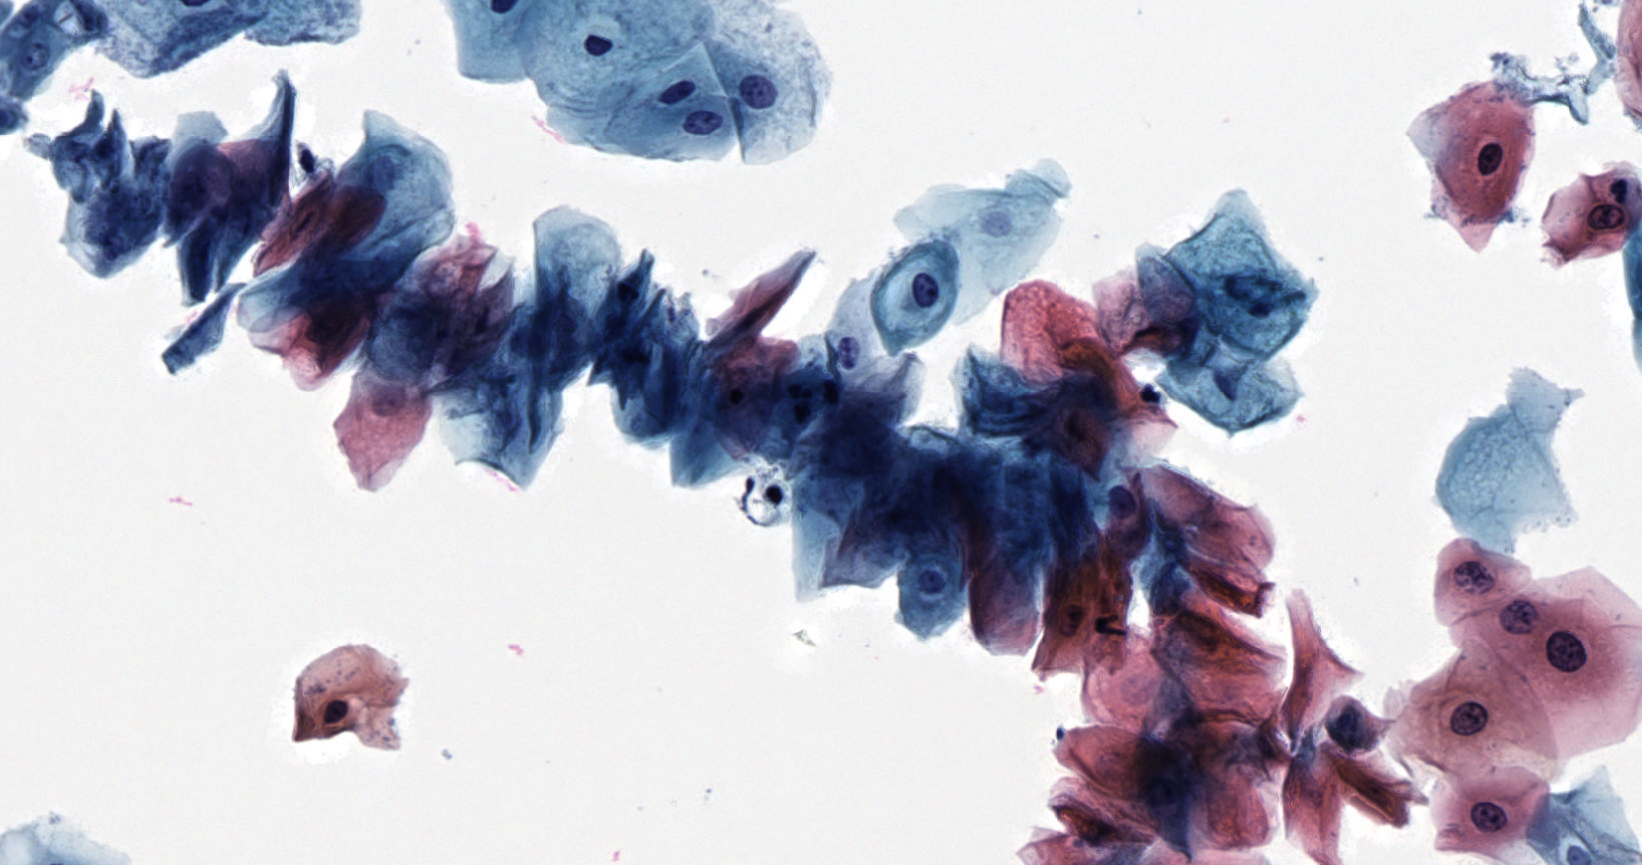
Gynecologic cytology (Pap test).
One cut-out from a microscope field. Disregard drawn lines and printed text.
This shows fungal organisms morphologically consistent with Candida spp.